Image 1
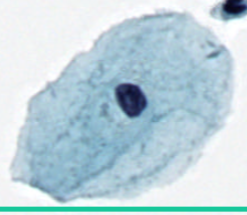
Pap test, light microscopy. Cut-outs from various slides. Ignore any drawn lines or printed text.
Finding: intermediate squamous cell(s)
Category: normal cellular component
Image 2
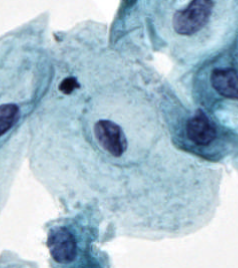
Finding: intermediate squamous cell(s)
Category: normal cellular component
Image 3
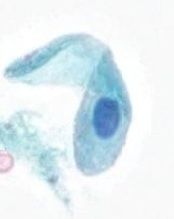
Finding: squamous metaplasia
Category: non-neoplastic finding
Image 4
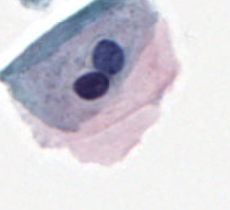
Finding: intermediate squamous cell(s)
Category: normal cellular component